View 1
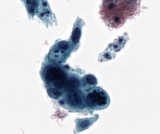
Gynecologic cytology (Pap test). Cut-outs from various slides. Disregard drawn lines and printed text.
High-grade squamous intraepithelial lesion (HSIL). Category: epithelial cell abnormality, squamous.
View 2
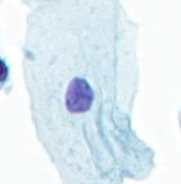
Seen here: intermediate squamous cell(s) (category: normal cellular component).
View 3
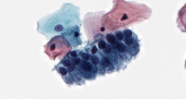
Endocervical glandular cell(s). Category: normal cellular component.
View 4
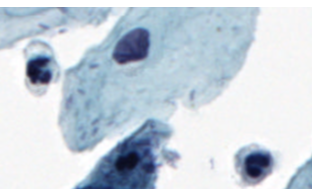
Seen here: intermediate squamous cell(s) (category: normal cellular component).
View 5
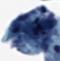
This shows Gardnerella vaginalis (shift in flora suggestive of bacterial vaginosis).